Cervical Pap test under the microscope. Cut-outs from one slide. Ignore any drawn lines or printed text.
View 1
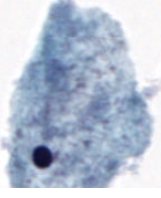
This shows superficial squamous cell(s).
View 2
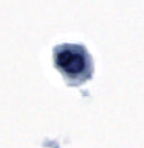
Interpretation: neutrophil(s).
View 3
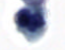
Read as neutrophil(s).
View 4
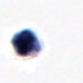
Neutrophil(s).